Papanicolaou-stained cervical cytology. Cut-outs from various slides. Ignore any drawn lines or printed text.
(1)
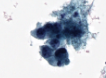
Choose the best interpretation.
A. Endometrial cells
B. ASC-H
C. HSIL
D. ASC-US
C. HSIL
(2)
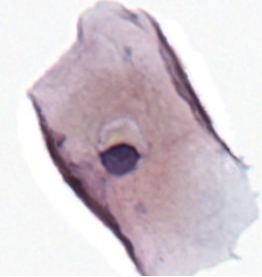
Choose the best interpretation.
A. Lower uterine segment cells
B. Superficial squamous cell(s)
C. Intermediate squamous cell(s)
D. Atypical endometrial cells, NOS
B. Superficial squamous cell(s)
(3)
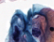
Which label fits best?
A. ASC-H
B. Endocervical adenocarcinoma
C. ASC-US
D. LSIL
D. LSIL